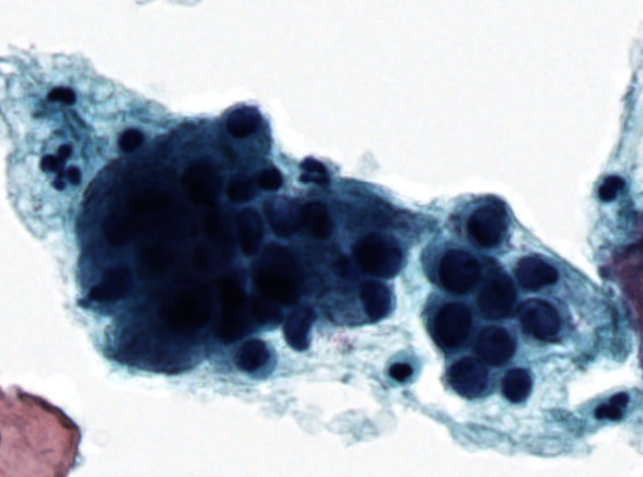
Papanicolaou-stained cervical cytology.
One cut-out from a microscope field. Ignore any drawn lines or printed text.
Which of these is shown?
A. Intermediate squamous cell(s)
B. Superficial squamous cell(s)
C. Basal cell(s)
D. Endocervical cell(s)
D. Endocervical cell(s)